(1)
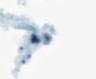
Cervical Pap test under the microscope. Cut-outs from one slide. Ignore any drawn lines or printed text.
The finding here is Trichomonas vaginalis.
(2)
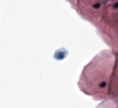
Trichomonas vaginalis.
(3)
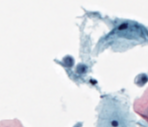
Interpretation: Trichomonas vaginalis.
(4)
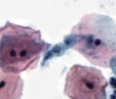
Seen here: Trichomonas vaginalis (category: organism).
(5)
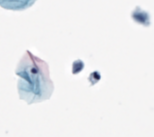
This shows Trichomonas vaginalis.
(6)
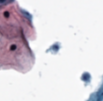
The finding here is Trichomonas vaginalis.
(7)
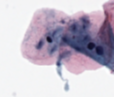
Trichomonas vaginalis. Category: organism.
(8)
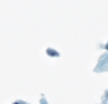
The finding here is Trichomonas vaginalis.